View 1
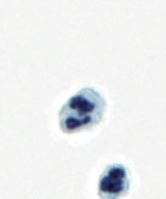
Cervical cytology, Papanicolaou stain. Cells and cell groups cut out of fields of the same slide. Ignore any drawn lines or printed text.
{"finding": "neutrophil(s)"}
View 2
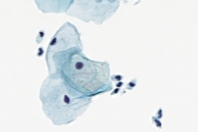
{"finding": "intermediate squamous cell(s)", "category": "normal cellular component"}